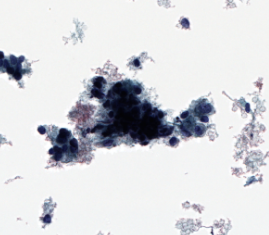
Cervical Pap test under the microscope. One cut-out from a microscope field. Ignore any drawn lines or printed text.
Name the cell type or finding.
Seen here: HSIL (category: epithelial cell abnormality, squamous).